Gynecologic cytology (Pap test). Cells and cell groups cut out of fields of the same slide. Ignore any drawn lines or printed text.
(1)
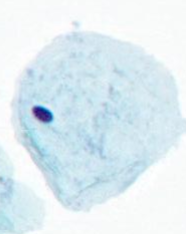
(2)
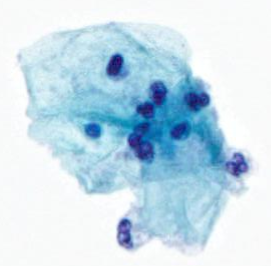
Image 1: superficial squamous cell(s)
Image 2: intermediate squamous cell(s)